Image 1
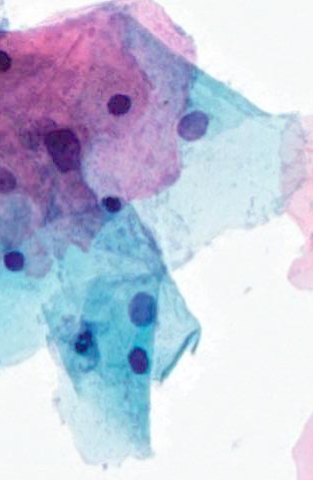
Pap test, light microscopy.
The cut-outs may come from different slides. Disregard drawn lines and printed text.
Finding: intermediate squamous cell(s)
Category: normal cellular component
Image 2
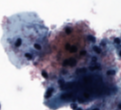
Finding: Gardnerella vaginalis (shift in flora suggestive of bacterial vaginosis)
Category: organism
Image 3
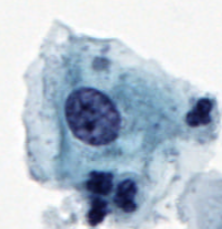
Finding: squamous cell(s) with repair
Category: non-neoplastic finding
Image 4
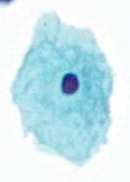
Finding: superficial squamous cell(s)
Category: normal cellular component
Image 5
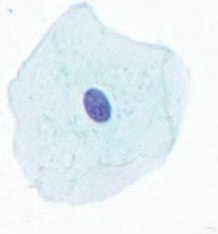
Finding: intermediate squamous cell(s)
Category: normal cellular component